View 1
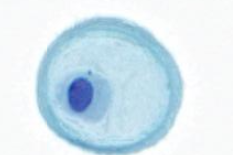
Gynecologic cytology (Pap test).
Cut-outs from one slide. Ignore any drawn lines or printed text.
{"finding": "intermediate squamous cell(s)", "category": "normal cellular component"}
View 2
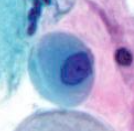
{"finding": "squamous metaplasia", "category": "non-neoplastic finding"}
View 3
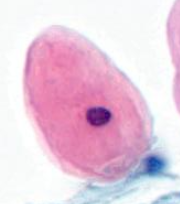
{"finding": "superficial squamous cell(s)", "category": "normal cellular component"}
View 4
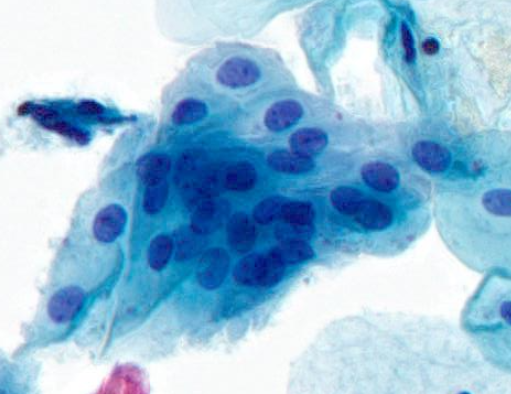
{"finding": "squamous metaplasia", "category": "non-neoplastic finding"}
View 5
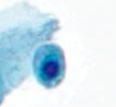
{"finding": "squamous metaplasia", "category": "non-neoplastic finding"}